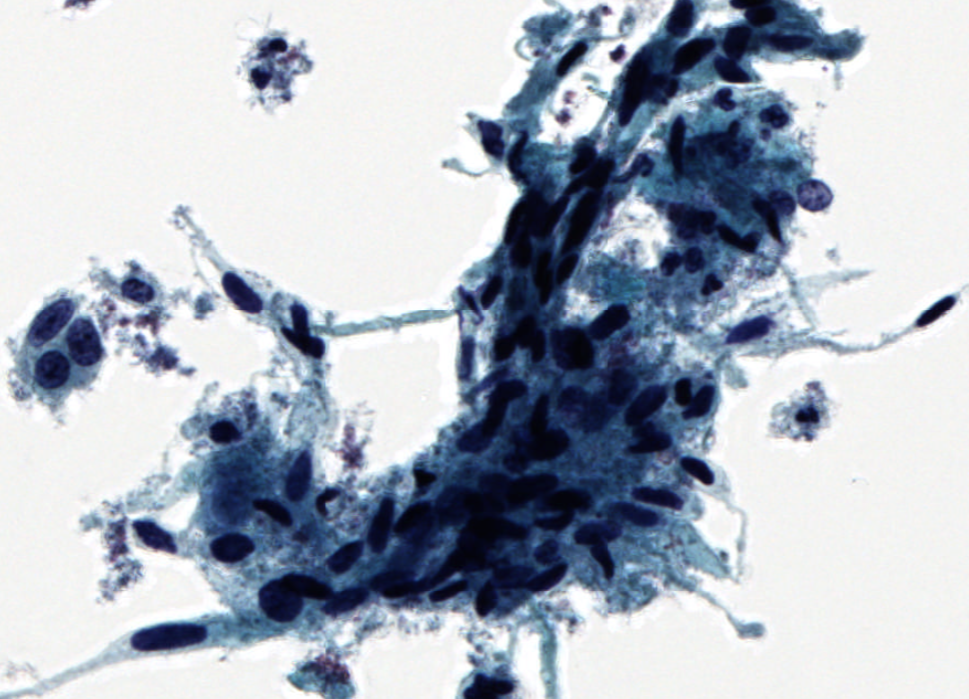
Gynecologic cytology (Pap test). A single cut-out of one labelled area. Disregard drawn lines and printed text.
The finding here is squamous cell carcinoma (SCC).